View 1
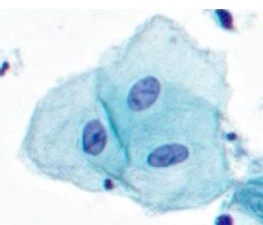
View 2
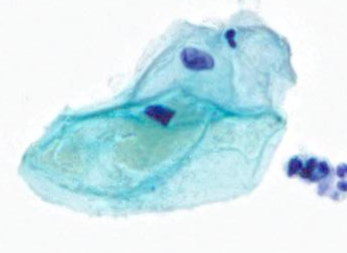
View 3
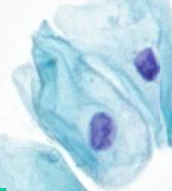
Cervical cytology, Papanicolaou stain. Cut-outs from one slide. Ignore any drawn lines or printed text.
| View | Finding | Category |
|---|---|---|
| 1 | intermediate squamous cell(s) | normal cellular component |
| 2 | intermediate squamous cell(s) | normal cellular component |
| 3 | intermediate squamous cell(s) | normal cellular component |